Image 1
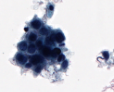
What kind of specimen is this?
Cervical cytology, Papanicolaou stain.
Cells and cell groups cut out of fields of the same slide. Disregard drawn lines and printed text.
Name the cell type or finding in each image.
Squamous cell carcinoma (SCC).
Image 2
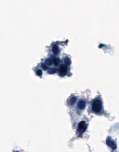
Interpretation: high-grade squamous intraepithelial lesion (HSIL).
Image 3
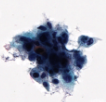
The finding here is squamous metaplasia.
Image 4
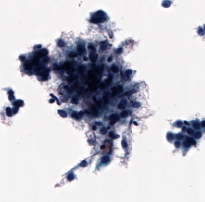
Squamous cell carcinoma (SCC).
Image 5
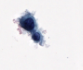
Interpretation: high-grade squamous intraepithelial lesion (HSIL).